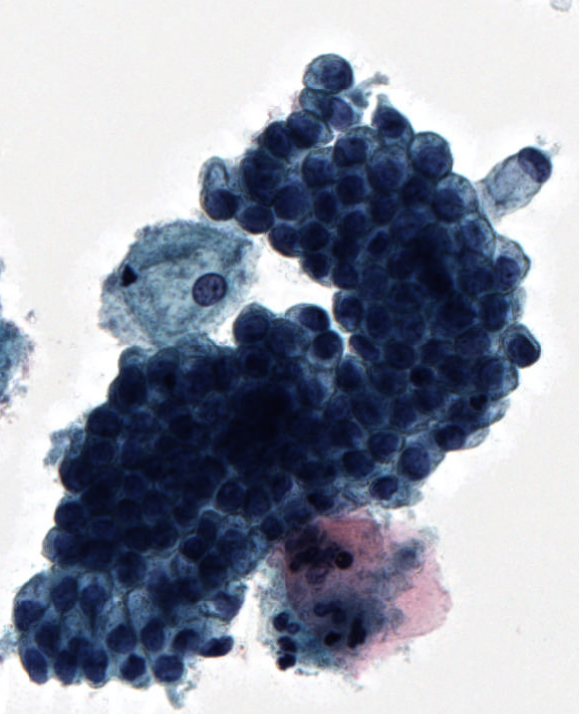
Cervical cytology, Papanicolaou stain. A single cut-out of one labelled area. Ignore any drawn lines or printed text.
Endocervical cell(s). Category: normal cellular component.